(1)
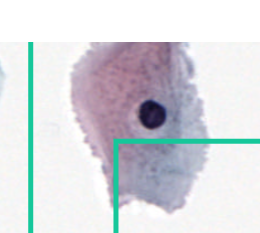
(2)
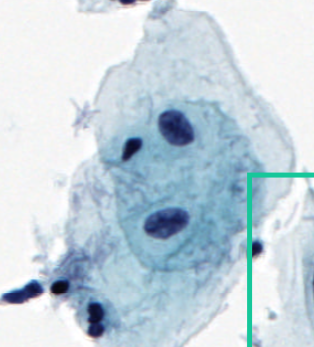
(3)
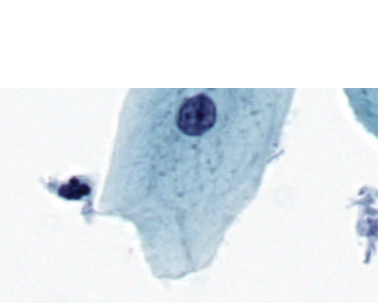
Cervical cytology, Papanicolaou stain.
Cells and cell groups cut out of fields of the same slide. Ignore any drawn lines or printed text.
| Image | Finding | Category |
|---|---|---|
| 1 | Gardnerella vaginalis | organism |
| 2 | intermediate squamous cell(s) | normal cellular component |
| 3 | intermediate squamous cell(s) | normal cellular component |